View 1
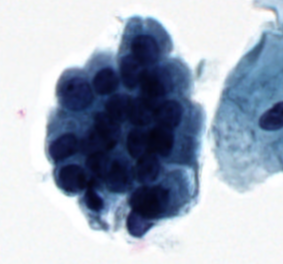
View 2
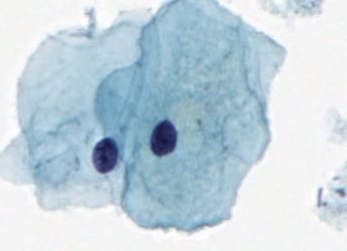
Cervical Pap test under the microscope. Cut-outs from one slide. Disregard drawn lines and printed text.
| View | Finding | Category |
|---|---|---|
| 1 | endocervical glandular cell(s) | normal cellular component |
| 2 | intermediate squamous cell(s) | normal cellular component |